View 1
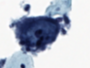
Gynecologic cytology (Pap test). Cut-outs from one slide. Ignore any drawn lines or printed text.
Finding: Gardnerella vaginalis
Category: organism
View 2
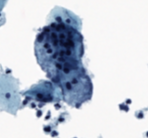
Finding: Gardnerella vaginalis
Category: organism